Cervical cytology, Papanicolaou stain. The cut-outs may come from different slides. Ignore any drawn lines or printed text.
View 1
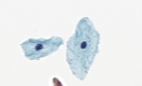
The finding here is superficial squamous cell(s).
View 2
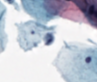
Read as Trichomonas vaginalis.
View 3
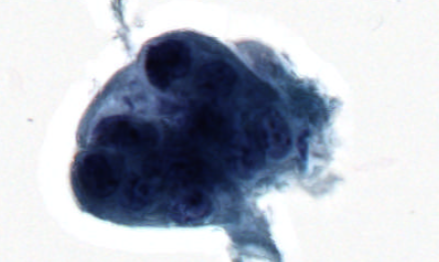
Atypical glandular cells, favor neoplastic (AGC-FN). Category: epithelial cell abnormality, glandular.
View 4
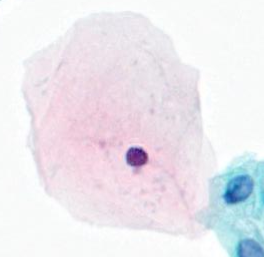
This shows superficial squamous cell(s).
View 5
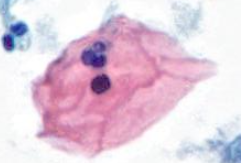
Superficial squamous cell(s).
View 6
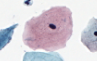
Read as superficial squamous cell(s).
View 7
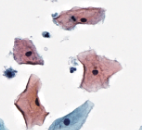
The finding here is superficial squamous cell(s).
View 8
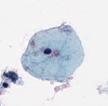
Intermediate squamous cell(s).